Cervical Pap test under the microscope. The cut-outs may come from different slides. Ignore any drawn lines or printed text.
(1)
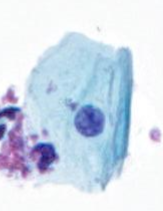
Intermediate squamous cell(s). Category: normal cellular component.
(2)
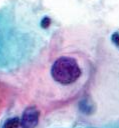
The finding here is low-grade squamous intraepithelial lesion (LSIL).
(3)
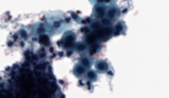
Parabasal cell(s). Category: normal cellular component.
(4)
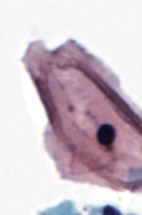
Seen here: superficial squamous cell(s) (category: normal cellular component).
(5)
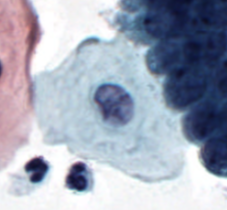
Intermediate squamous cell(s).